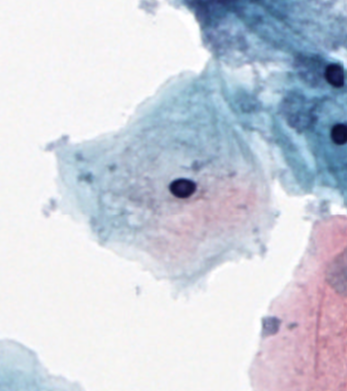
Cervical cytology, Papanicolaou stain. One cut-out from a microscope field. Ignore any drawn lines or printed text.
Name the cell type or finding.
Read as Gardnerella vaginalis.